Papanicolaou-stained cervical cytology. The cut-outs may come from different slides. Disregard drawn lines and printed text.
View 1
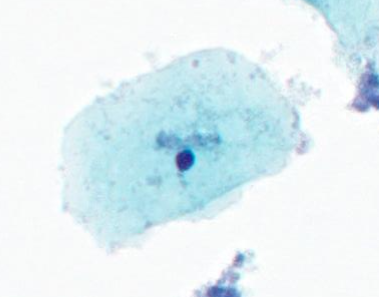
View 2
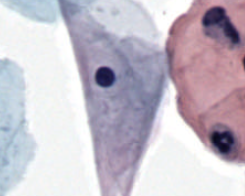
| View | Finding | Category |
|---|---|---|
| 1 | superficial squamous cell(s) | normal cellular component |
| 2 | superficial squamous cell(s) | normal cellular component |